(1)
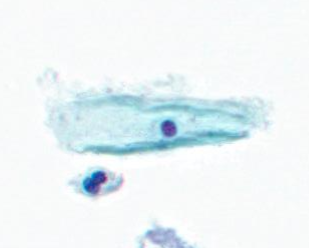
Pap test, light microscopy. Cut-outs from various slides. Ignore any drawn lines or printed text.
Seen here: superficial squamous cell(s) (category: normal cellular component).
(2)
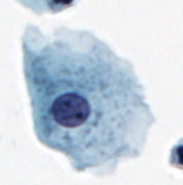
The finding here is intermediate squamous cell(s).
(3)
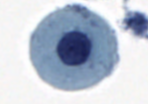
Parabasal cell(s).
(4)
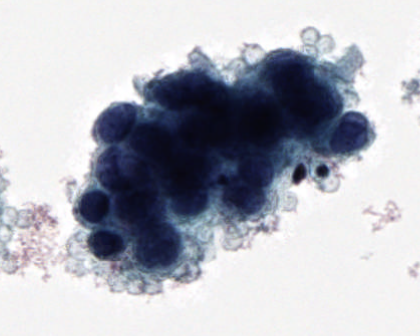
Atypical glandular cells, not otherwise specified (AGC-NOS).
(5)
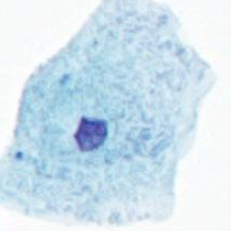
Read as shift in flora suggestive of bacterial vaginosis.
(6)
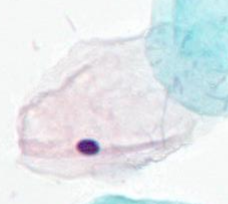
Superficial squamous cell(s). Category: normal cellular component.